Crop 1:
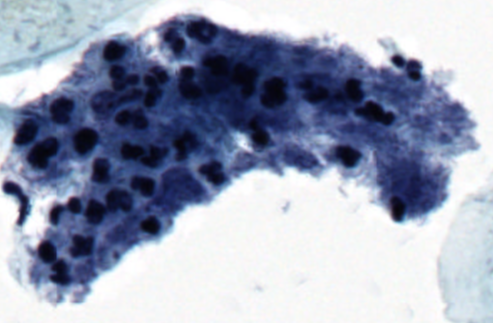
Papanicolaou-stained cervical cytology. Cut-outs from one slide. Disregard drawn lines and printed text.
Finding: endocervical glandular cell(s)
Category: normal cellular component
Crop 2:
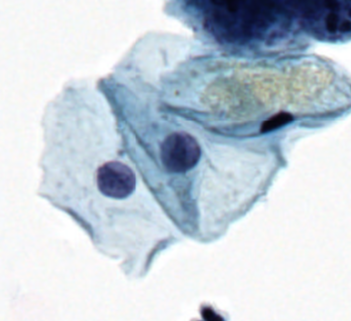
Finding: intermediate squamous cell(s)
Category: normal cellular component
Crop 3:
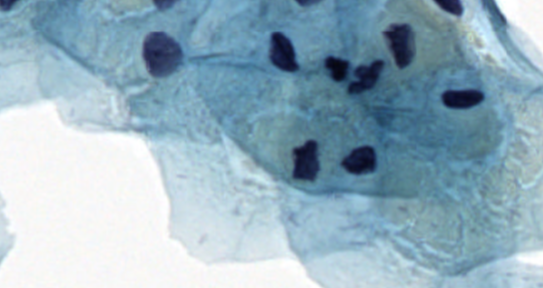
Finding: intermediate squamous cell(s)
Category: normal cellular component
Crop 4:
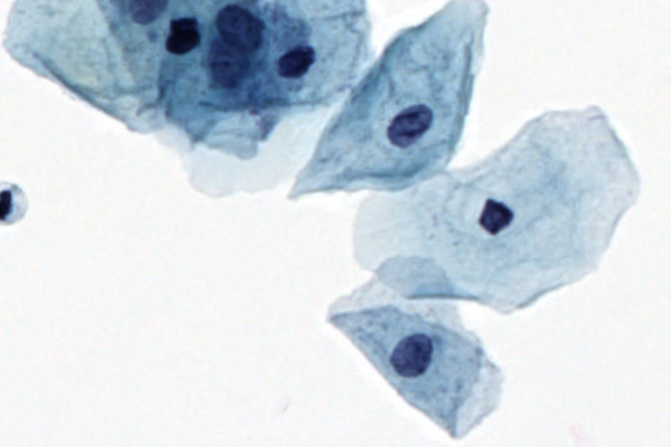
Finding: intermediate squamous cell(s)
Category: normal cellular component
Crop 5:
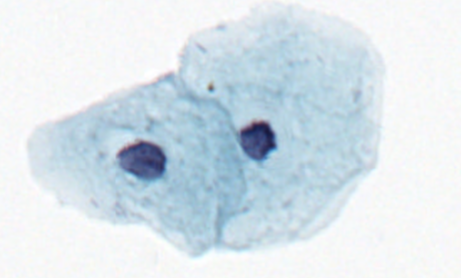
Finding: intermediate squamous cell(s)
Category: normal cellular component
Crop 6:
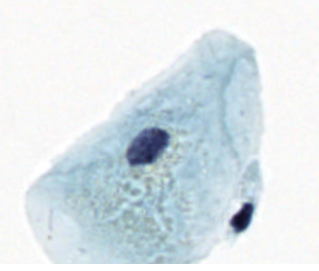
Finding: intermediate squamous cell(s)
Category: normal cellular component
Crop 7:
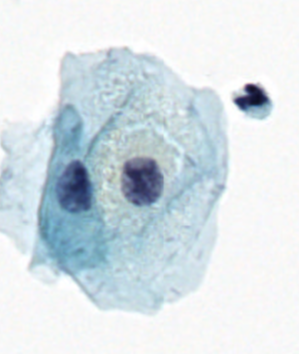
Finding: intermediate squamous cell(s)
Category: normal cellular component
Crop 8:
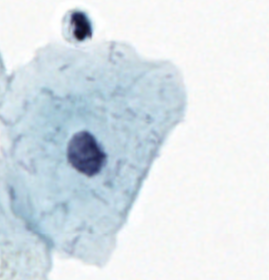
Finding: intermediate squamous cell(s)
Category: normal cellular component